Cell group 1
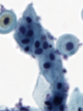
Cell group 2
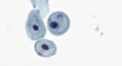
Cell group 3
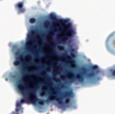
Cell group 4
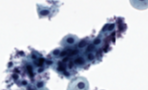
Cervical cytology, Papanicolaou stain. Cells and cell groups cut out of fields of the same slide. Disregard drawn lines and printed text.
Cell group 1: atypical squamous cells, cannot exclude HSIL (ASC-H)
Cell group 2: parabasal cell(s)
Cell group 3: atypical squamous cells, cannot exclude HSIL (ASC-H)
Cell group 4: atypical squamous cells, cannot exclude HSIL (ASC-H)